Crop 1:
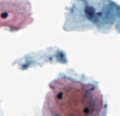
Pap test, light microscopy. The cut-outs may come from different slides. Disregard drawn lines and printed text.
Seen here: Trichomonas vaginalis (category: organism).
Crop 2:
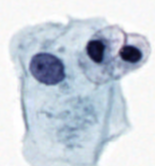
Interpretation: intermediate squamous cell(s).
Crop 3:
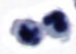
This shows polymorphonuclear neutrophil(s).
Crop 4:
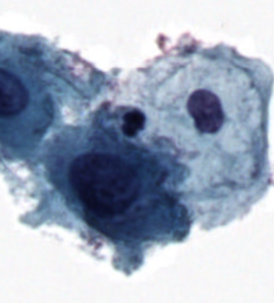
This shows atypical squamous cells of undetermined significance (ASC-US).
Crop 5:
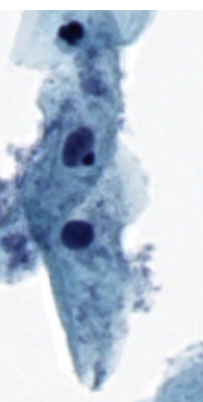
This shows Gardnerella vaginalis.
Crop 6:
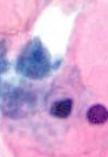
Read as Trichomonas vaginalis.